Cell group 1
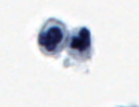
Gynecologic cytology (Pap test).
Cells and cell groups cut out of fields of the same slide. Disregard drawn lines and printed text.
Interpretation: neutrophil(s).
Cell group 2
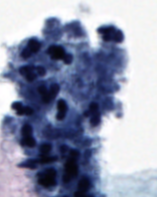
Read as neutrophil(s).
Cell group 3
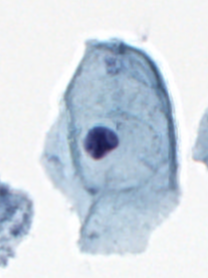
Interpretation: intermediate squamous cell(s).
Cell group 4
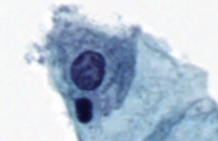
The finding here is intermediate squamous cell(s).